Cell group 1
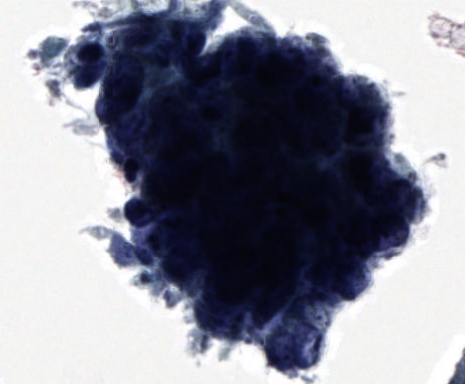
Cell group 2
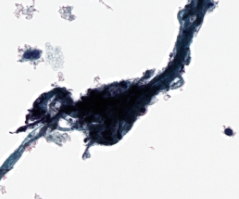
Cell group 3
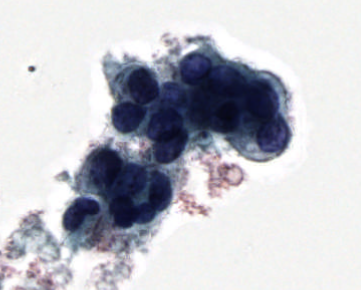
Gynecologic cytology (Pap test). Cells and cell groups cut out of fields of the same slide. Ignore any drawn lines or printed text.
Cell group 1: high-grade squamous intraepithelial lesion (HSIL)
Cell group 2: high-grade squamous intraepithelial lesion (HSIL)
Cell group 3: high-grade squamous intraepithelial lesion (HSIL)